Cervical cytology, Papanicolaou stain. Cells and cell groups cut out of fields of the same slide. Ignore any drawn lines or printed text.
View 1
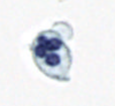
{"finding": "neutrophil(s)"}
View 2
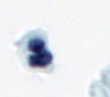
{"finding": "neutrophil(s)"}
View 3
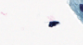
{"finding": "neutrophil(s)"}